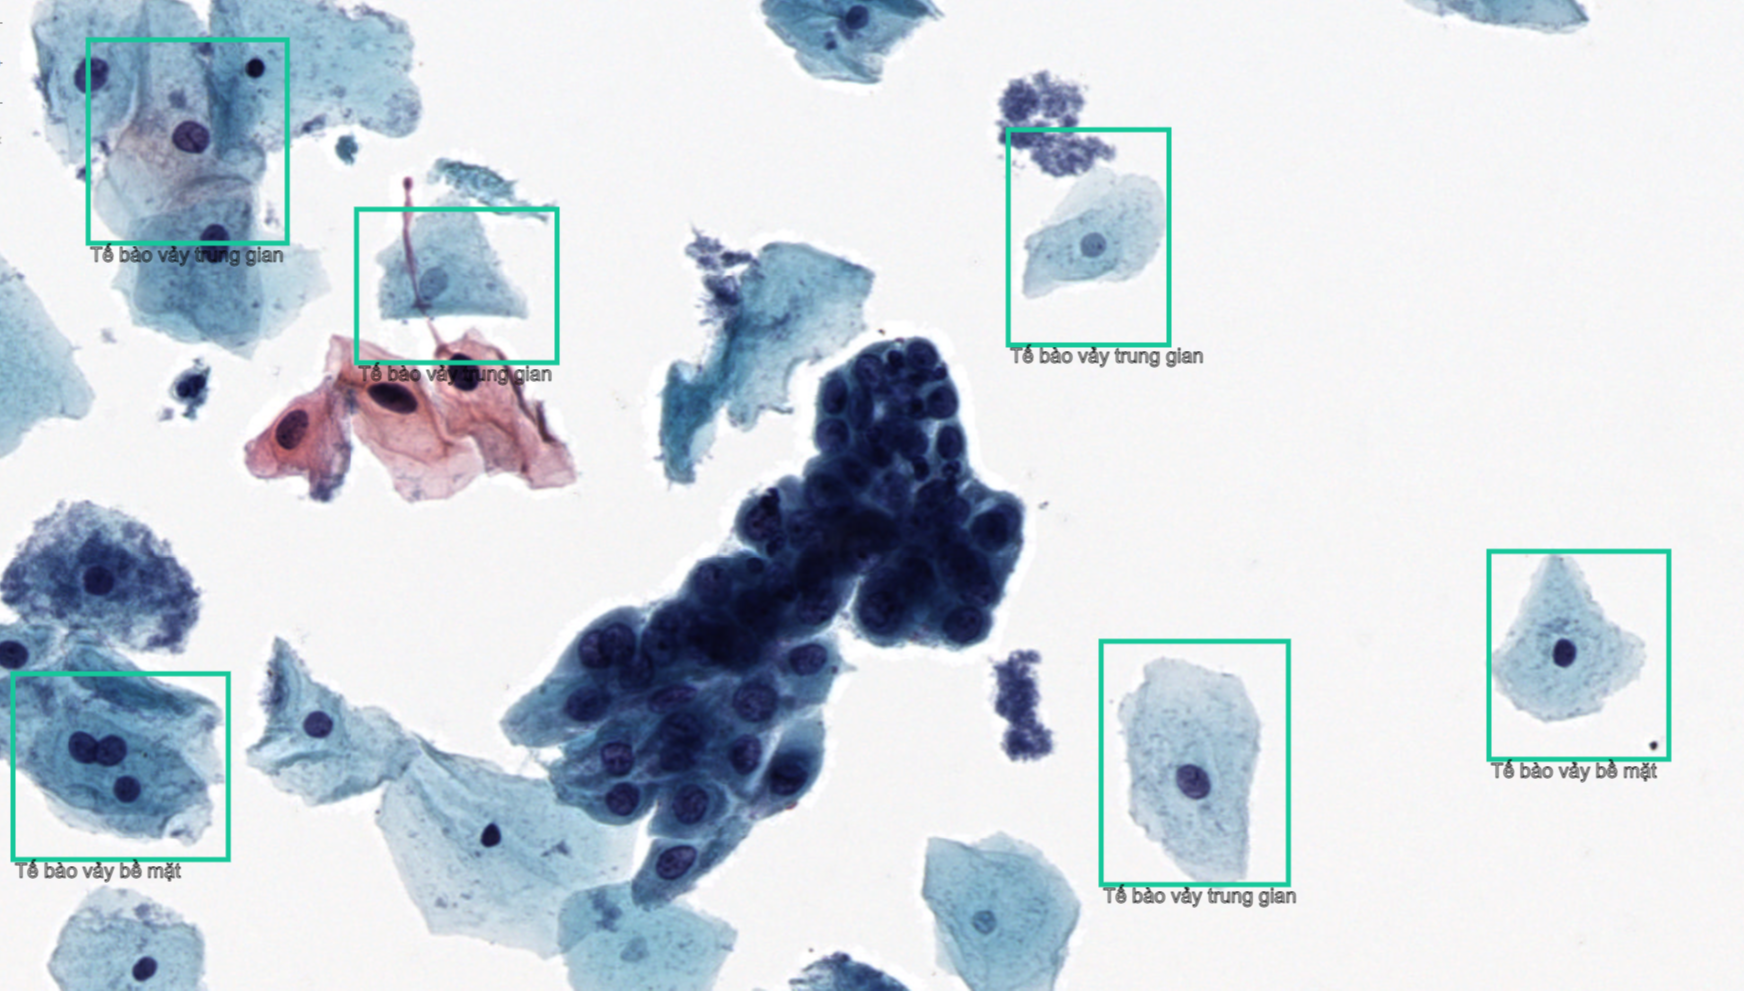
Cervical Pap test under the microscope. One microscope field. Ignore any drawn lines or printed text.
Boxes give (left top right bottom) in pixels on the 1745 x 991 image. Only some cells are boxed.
- (14 674 229 860): superficial squamous cell(s)
- (89 40 288 244): intermediate squamous cell(s)
- (242 652 422 831): intermediate squamous cell(s)
- (357 210 558 363): intermediate squamous cell(s)
- (1009 130 1169 345): intermediate squamous cell(s)
- (1102 642 1289 885): intermediate squamous cell(s)
- (1489 552 1669 760): superficial squamous cell(s)